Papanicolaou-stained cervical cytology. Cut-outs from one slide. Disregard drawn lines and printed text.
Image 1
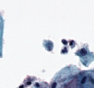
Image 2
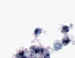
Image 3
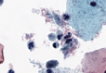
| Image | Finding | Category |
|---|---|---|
| 1 | Trichomonas vaginalis | organism |
| 2 | Trichomonas vaginalis | organism |
| 3 | Trichomonas vaginalis | organism |